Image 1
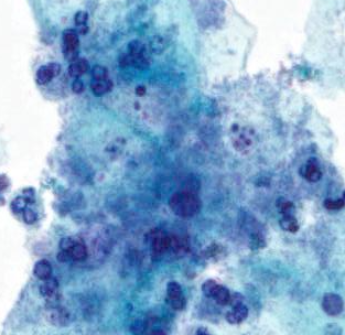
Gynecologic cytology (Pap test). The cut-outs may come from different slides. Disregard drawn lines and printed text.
Seen here: shift in flora suggestive of bacterial vaginosis (category: organism).
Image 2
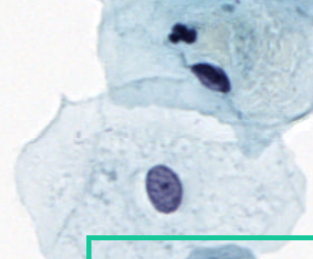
Read as intermediate squamous cell(s).
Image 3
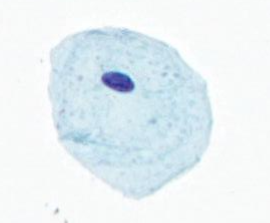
Intermediate squamous cell(s).
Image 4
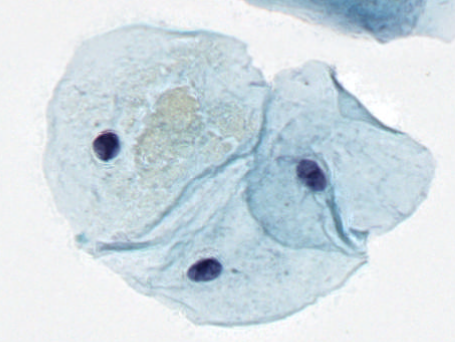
This shows superficial squamous cell(s).
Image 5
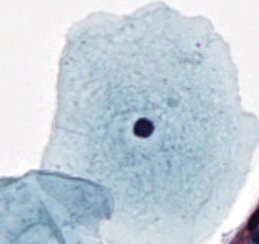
The finding here is superficial squamous cell(s).